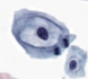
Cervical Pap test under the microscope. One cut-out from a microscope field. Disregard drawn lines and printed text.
This shows low-grade squamous intraepithelial lesion (LSIL).